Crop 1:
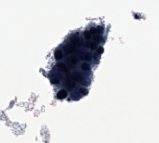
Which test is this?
Gynecologic cytology (Pap test).
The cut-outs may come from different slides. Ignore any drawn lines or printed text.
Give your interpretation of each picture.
Seen here: high-grade squamous intraepithelial lesion (HSIL) (category: epithelial cell abnormality, squamous).
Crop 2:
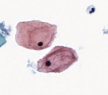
Superficial squamous cell(s). Category: normal cellular component.
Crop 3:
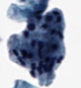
Read as endocervical cell(s).
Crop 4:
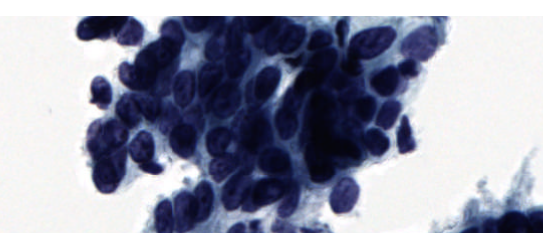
This shows atypical squamous cells, cannot exclude HSIL (ASC-H).
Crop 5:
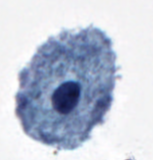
The finding here is squamous metaplasia.